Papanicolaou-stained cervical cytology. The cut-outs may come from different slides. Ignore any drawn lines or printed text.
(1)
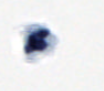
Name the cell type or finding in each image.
The finding here is neutrophil(s).
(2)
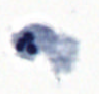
This shows neutrophil(s).
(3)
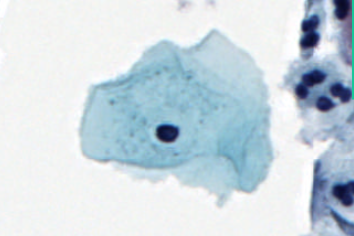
Superficial squamous cell(s). Category: normal cellular component.
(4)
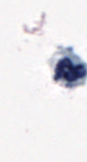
Read as neutrophil(s).
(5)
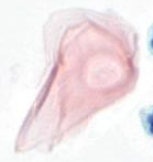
Read as superficial squamous cell(s).
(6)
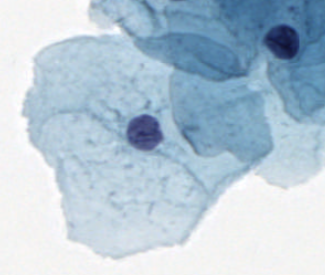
Intermediate squamous cell(s).
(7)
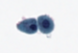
Read as basal cell(s).
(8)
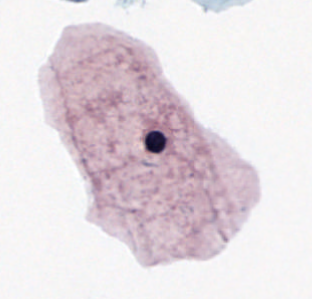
Interpretation: superficial squamous cell(s).